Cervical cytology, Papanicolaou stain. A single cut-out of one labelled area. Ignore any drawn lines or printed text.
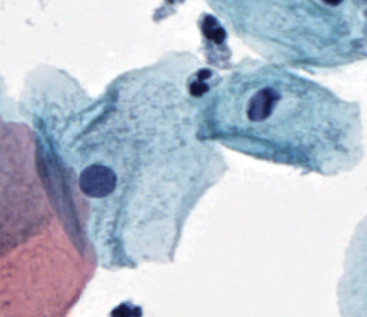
Seen here: intermediate squamous cell(s) (category: normal cellular component).